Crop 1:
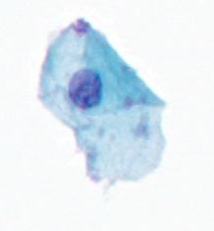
Papanicolaou-stained cervical cytology.
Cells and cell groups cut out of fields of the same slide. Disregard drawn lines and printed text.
This shows intermediate squamous cell(s).
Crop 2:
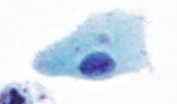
This shows intermediate squamous cell(s).
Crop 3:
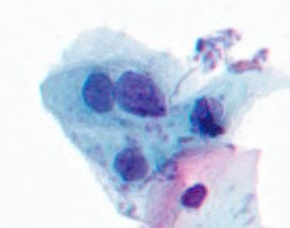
Seen here: low-grade squamous intraepithelial lesion (LSIL) (category: epithelial cell abnormality, squamous).